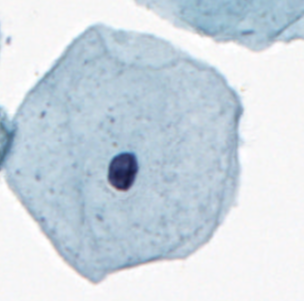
Cervical Pap test under the microscope.
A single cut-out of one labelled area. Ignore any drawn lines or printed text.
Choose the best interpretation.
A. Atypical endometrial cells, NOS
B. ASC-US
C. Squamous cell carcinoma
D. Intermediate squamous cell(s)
D. Intermediate squamous cell(s)